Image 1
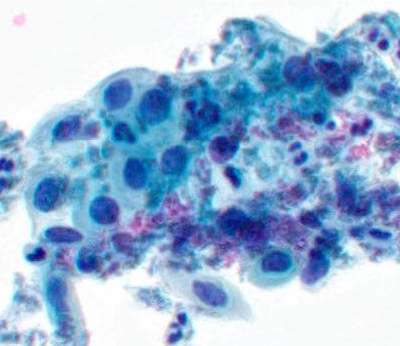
Cervical cytology, Papanicolaou stain.
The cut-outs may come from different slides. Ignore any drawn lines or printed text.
Finding: atypical squamous cells, cannot exclude HSIL (ASC-H)
Category: epithelial cell abnormality, squamous
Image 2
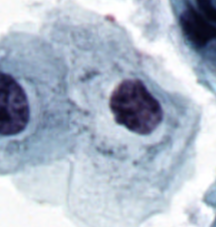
Finding: LSIL
Category: epithelial cell abnormality, squamous
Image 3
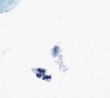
Finding: Trichomonas vaginalis
Category: organism
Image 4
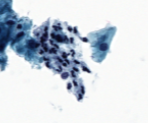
Finding: neutrophil(s)
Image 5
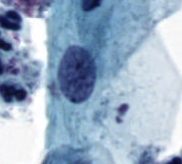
Finding: atypical squamous cells of undetermined significance (ASC-US)
Category: epithelial cell abnormality, squamous